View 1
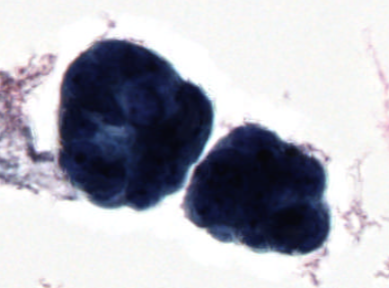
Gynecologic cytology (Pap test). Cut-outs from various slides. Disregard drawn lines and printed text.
Endocervical adenocarcinoma.
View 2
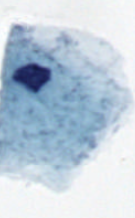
Seen here: superficial squamous cell(s) (category: normal cellular component).
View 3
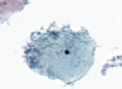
Gardnerella vaginalis.
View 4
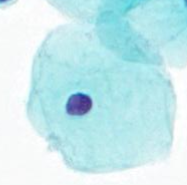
Read as superficial squamous cell(s).
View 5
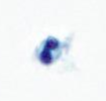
Neutrophil(s).